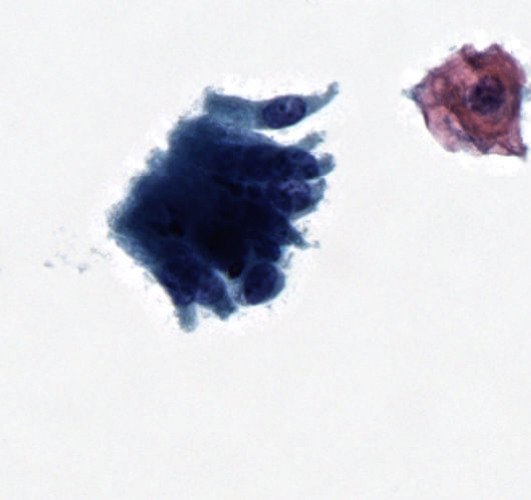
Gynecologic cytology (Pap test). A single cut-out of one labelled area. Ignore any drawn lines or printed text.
Seen here: endocervical glandular cell(s) (category: normal cellular component).